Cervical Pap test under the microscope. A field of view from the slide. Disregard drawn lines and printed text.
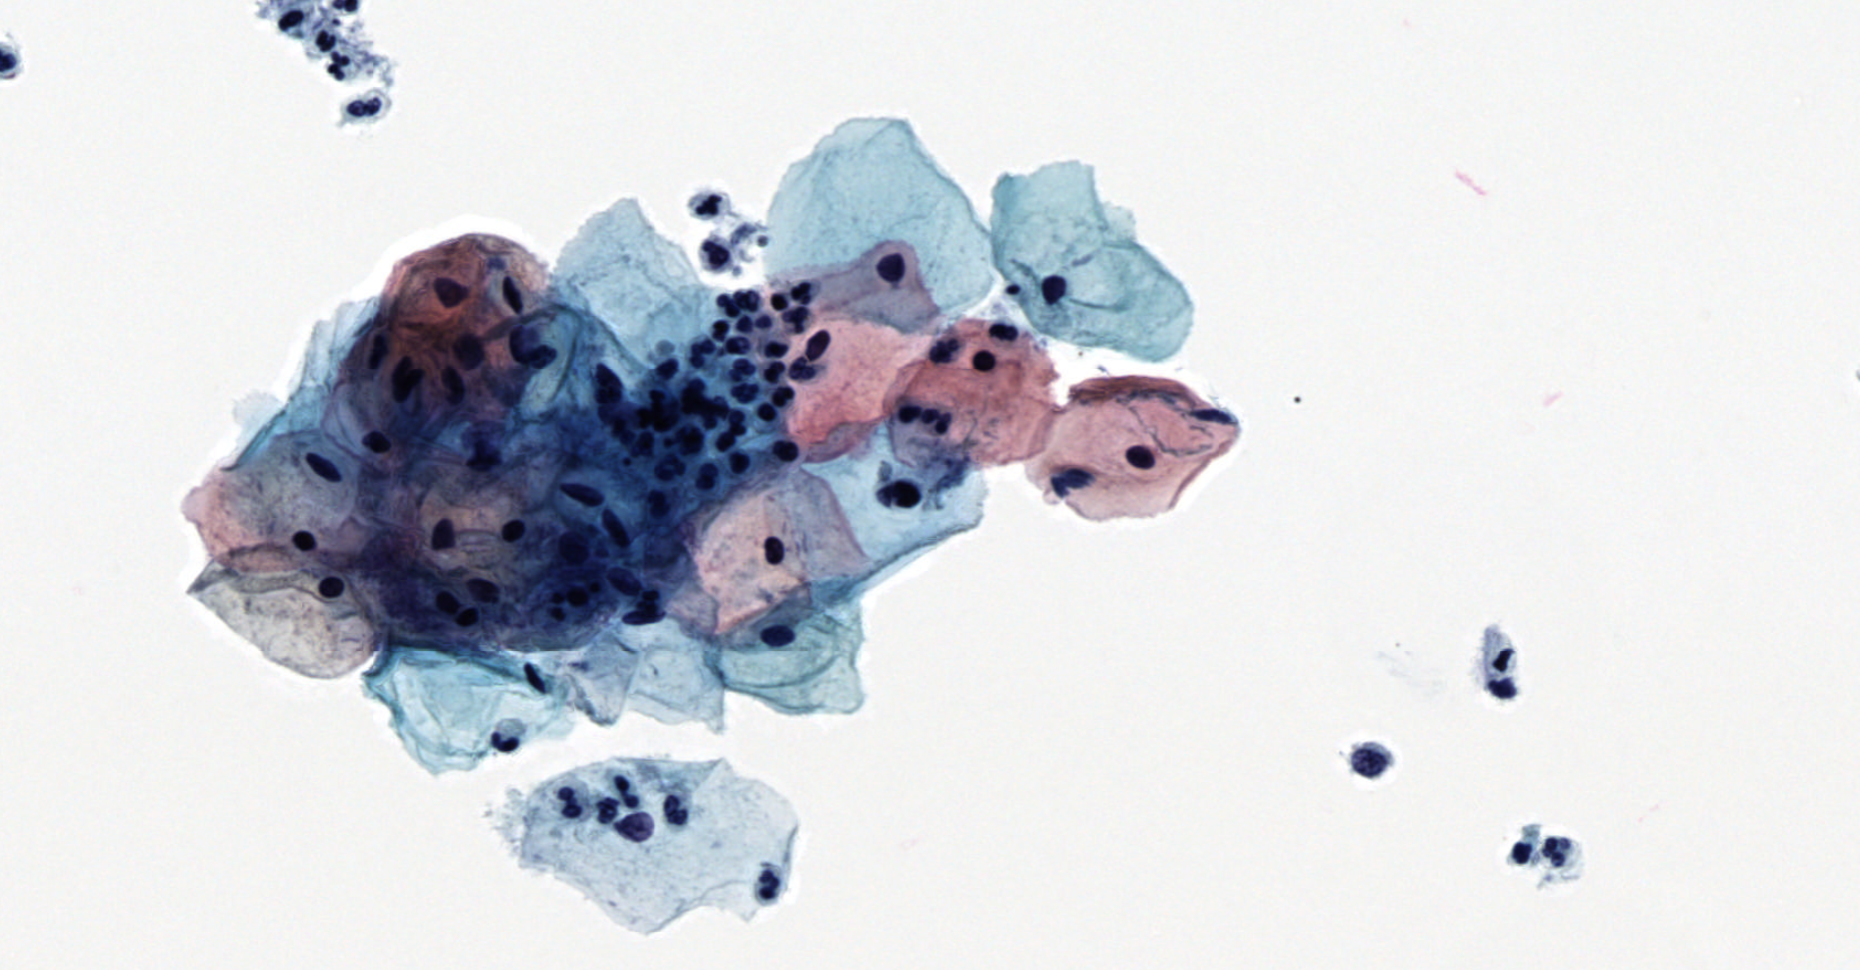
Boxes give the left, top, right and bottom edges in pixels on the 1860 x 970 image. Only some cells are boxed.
Intermediate squamous cell(s) at left=454, top=720, right=841, bottom=923